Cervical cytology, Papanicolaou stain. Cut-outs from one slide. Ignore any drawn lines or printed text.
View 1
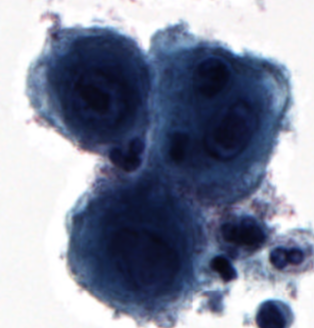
Finding: cell(s) infected with herpes simplex virus (HSV)
Category: organism
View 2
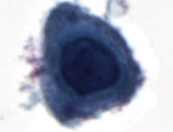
Finding: cell(s) infected with herpes simplex virus (HSV)
Category: organism
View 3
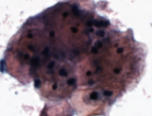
Finding: Gardnerella vaginalis (shift in flora suggestive of bacterial vaginosis)
Category: organism
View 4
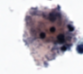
Finding: Gardnerella vaginalis (shift in flora suggestive of bacterial vaginosis)
Category: organism
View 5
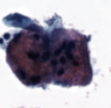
Finding: Gardnerella vaginalis (shift in flora suggestive of bacterial vaginosis)
Category: organism
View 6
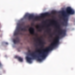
Finding: Gardnerella vaginalis (shift in flora suggestive of bacterial vaginosis)
Category: organism